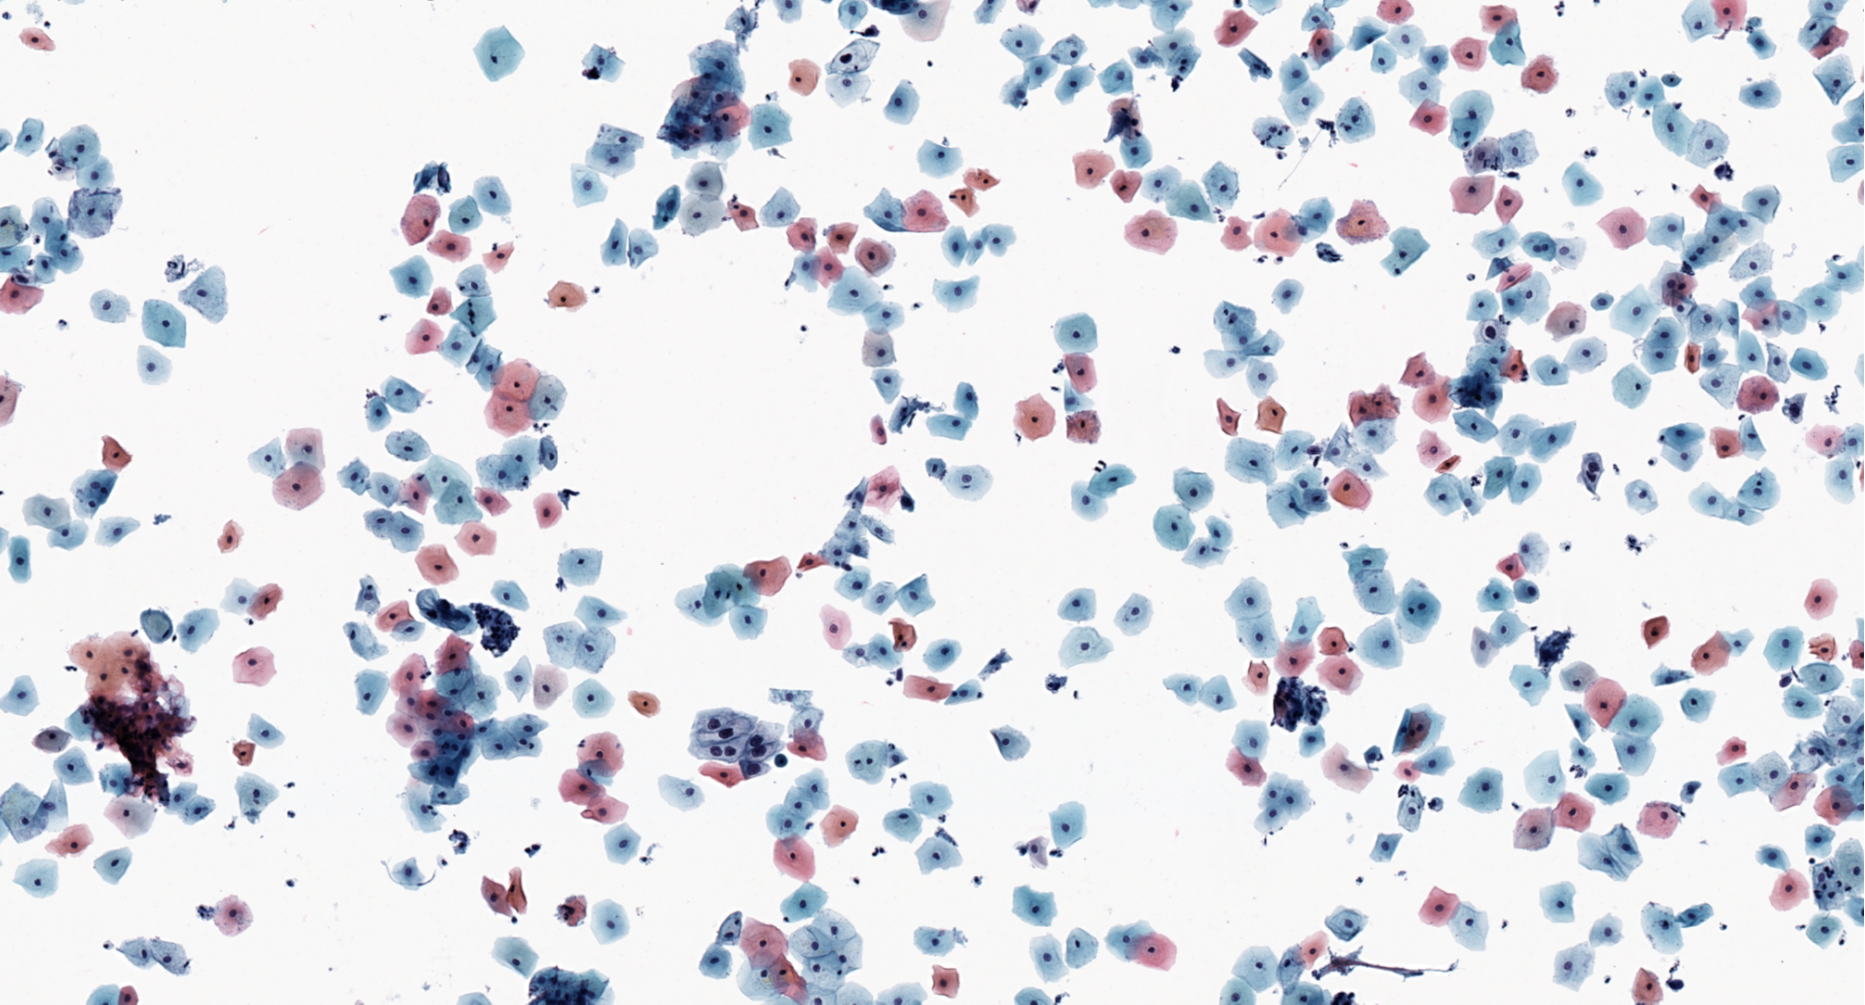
Pap test, light microscopy.
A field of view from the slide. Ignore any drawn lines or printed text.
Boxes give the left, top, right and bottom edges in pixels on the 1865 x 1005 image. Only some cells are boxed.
- left=664, top=694, right=801, bottom=780: low-grade squamous intraepithelial lesion (LSIL)
- left=684, top=703, right=785, bottom=786: low-grade squamous intraepithelial lesion (LSIL)
- left=809, top=31, right=897, bottom=83: atypical squamous cells of undetermined significance (ASC-US)
- left=1471, top=311, right=1515, bottom=352: low-grade squamous intraepithelial lesion (LSIL)
- left=1570, top=436, right=1618, bottom=505: low-grade squamous intraepithelial lesion (LSIL)